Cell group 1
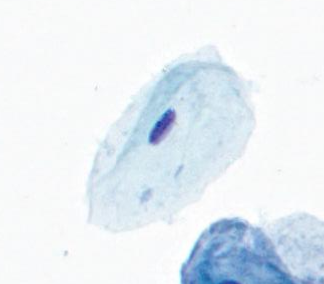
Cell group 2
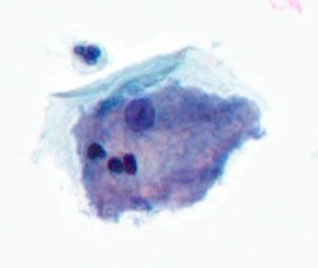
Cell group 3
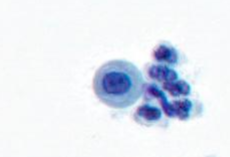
Pap test, light microscopy.
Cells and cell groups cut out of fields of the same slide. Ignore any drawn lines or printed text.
{"cell_group_1": "intermediate squamous cell(s)", "cell_group_2": "Gardnerella vaginalis", "cell_group_3": "parabasal cell(s)"}